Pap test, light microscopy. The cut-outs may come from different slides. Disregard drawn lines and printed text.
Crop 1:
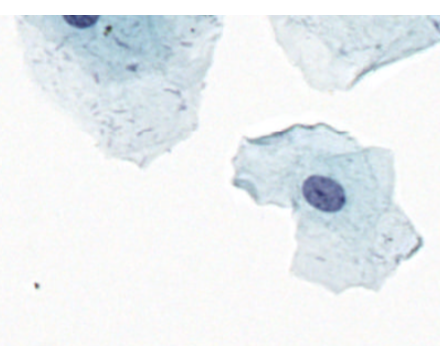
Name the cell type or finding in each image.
Seen here: intermediate squamous cell(s) (category: normal cellular component).
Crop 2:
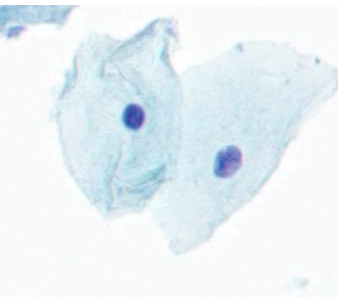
This shows intermediate squamous cell(s).